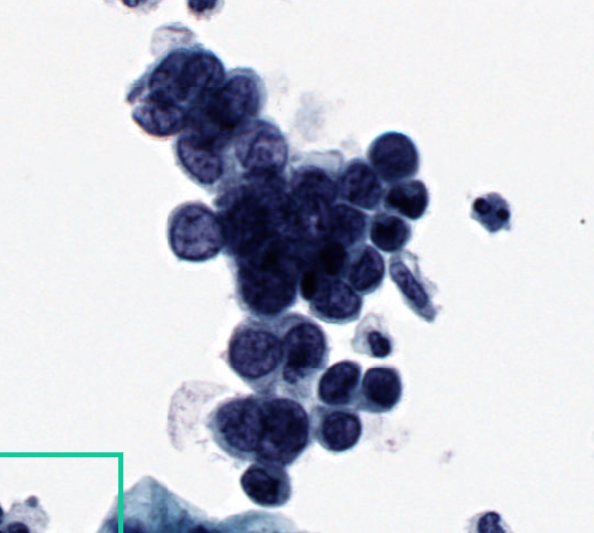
Cervical Pap test under the microscope.
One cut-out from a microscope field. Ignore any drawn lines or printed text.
This shows high-grade squamous intraepithelial lesion (HSIL).